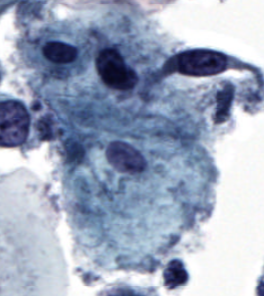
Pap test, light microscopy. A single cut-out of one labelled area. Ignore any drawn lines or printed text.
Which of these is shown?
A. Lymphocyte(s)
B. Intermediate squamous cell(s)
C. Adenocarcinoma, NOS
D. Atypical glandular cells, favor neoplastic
B. Intermediate squamous cell(s)